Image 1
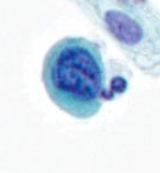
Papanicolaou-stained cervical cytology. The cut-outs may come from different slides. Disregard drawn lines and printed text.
HSIL. Category: epithelial cell abnormality, squamous.
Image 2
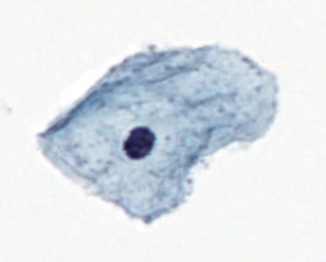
Read as intermediate squamous cell(s).
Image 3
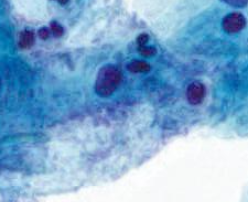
This shows shift in flora suggestive of bacterial vaginosis.